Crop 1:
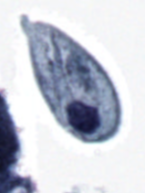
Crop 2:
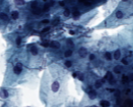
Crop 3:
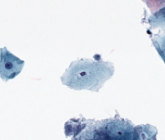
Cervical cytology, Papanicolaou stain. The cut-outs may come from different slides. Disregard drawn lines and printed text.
Crop 1: squamous metaplasia
Crop 2: Candida spp.
Crop 3: squamous cell(s) with a perinuclear halo